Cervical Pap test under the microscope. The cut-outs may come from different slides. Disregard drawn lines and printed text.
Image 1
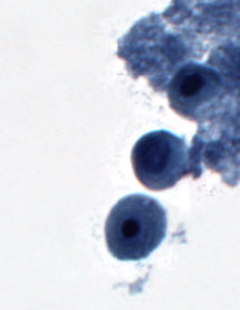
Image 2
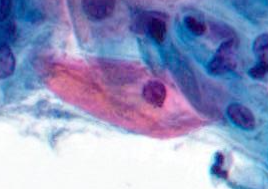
Image 1: parabasal cell(s)
Image 2: superficial squamous cell(s)